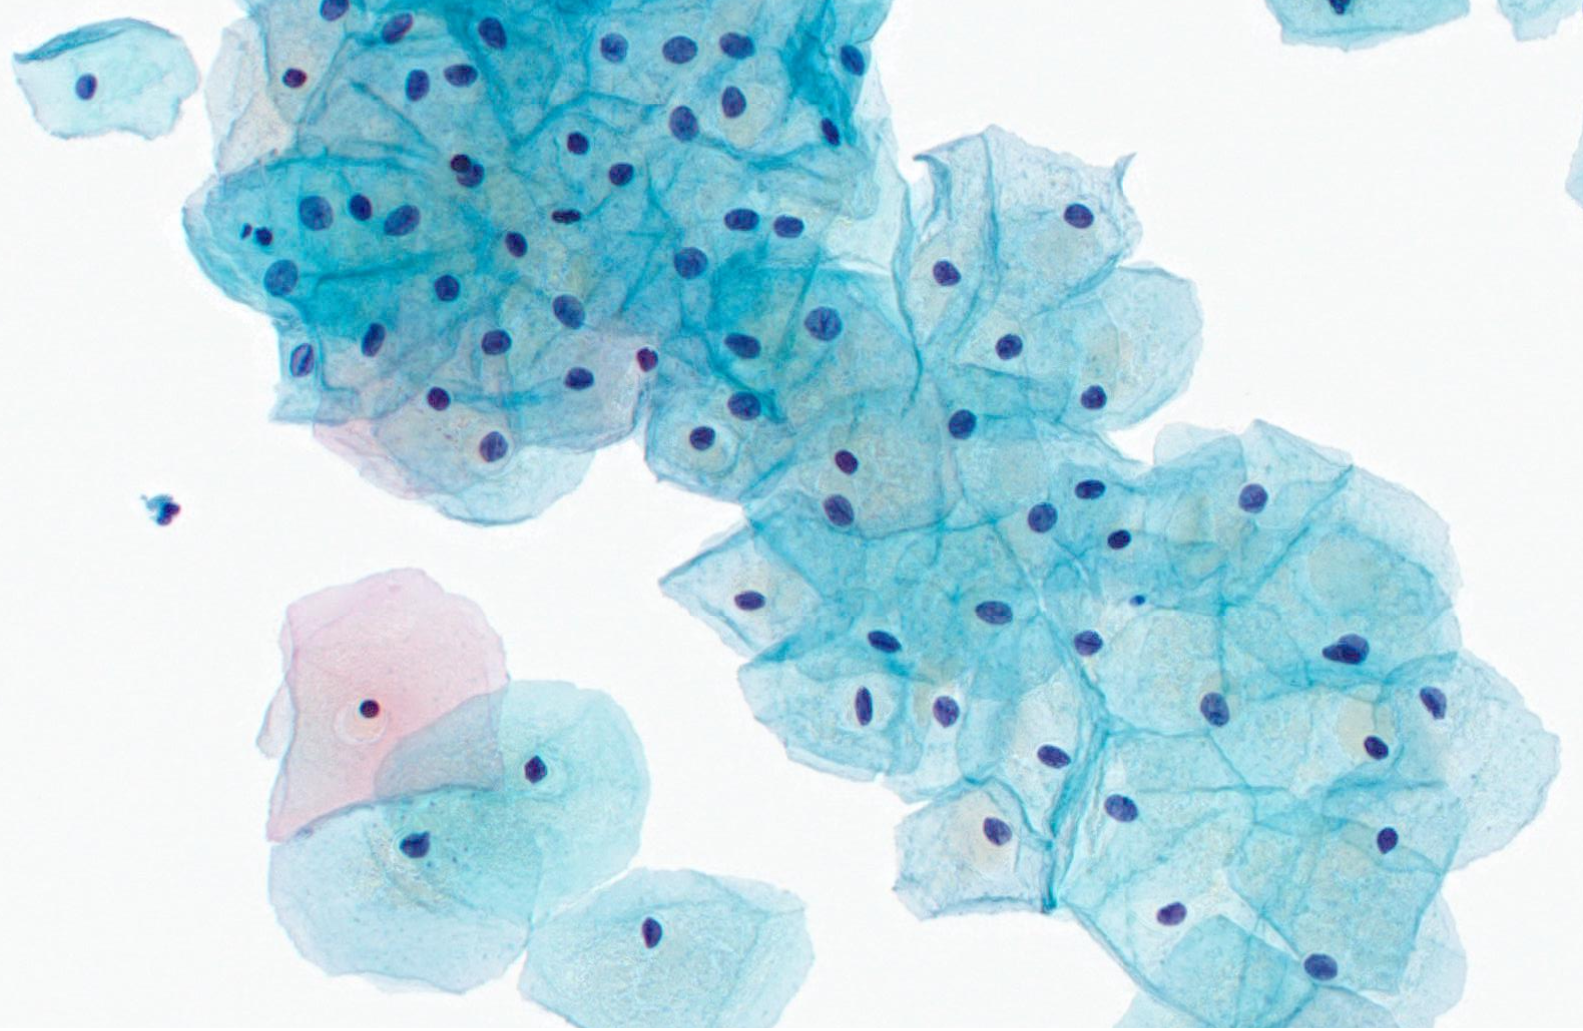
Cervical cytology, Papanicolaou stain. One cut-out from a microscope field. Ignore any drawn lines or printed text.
{"finding": "intermediate squamous cell(s)", "category": "normal cellular component"}